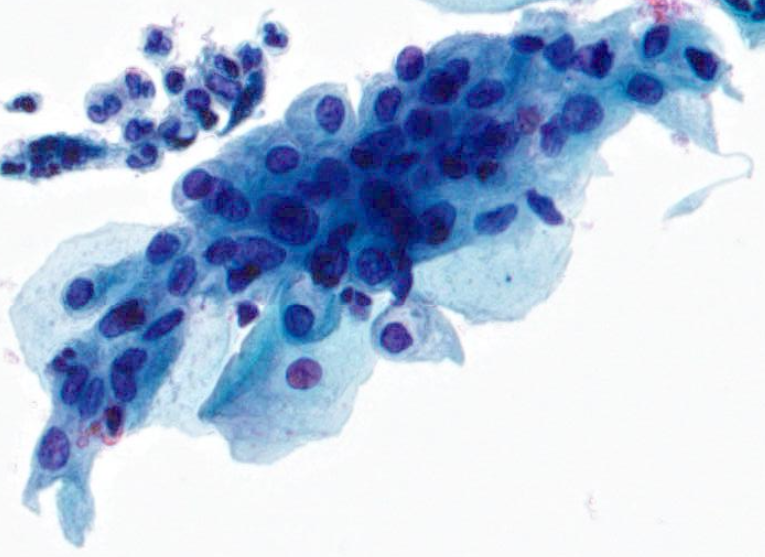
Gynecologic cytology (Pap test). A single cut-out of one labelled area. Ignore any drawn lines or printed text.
Atypical squamous cells, cannot exclude HSIL (ASC-H). Category: epithelial cell abnormality, squamous.